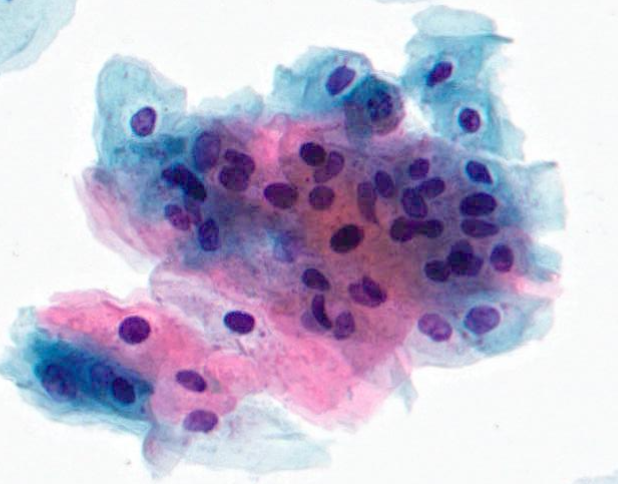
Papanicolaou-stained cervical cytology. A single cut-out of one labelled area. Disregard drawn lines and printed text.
The finding here is atypical squamous cells of undetermined significance (ASC-US).